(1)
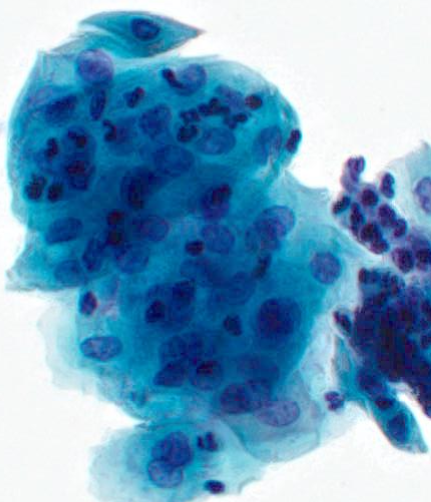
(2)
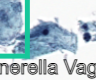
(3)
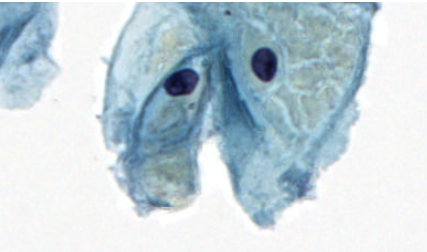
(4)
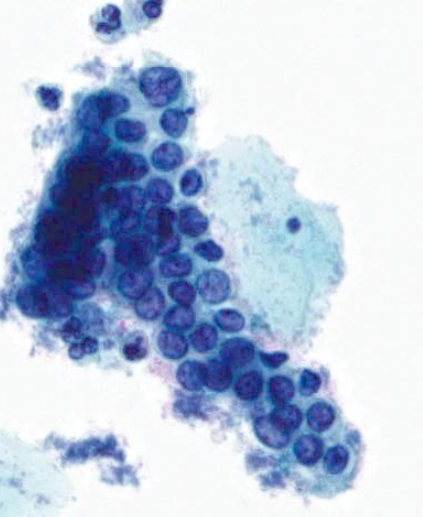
Pap test, light microscopy.
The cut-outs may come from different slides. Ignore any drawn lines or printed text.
Image 1: squamous metaplasia
Image 2: Gardnerella vaginalis
Image 3: intermediate squamous cell(s)
Image 4: endocervical cell(s)